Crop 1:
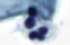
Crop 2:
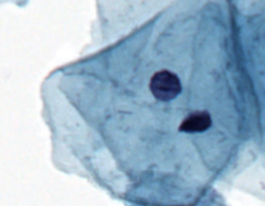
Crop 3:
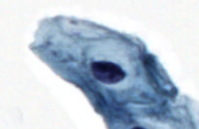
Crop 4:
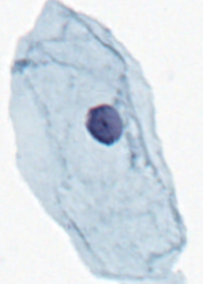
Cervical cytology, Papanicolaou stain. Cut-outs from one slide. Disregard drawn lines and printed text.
Crop 1: polymorphonuclear neutrophil(s)
Crop 2: intermediate squamous cell(s)
Crop 3: superficial squamous cell(s)
Crop 4: intermediate squamous cell(s)